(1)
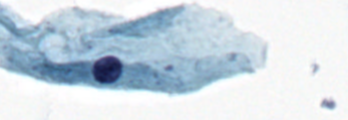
Papanicolaou-stained cervical cytology.
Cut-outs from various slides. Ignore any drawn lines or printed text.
Finding: intermediate squamous cell(s)
Category: normal cellular component
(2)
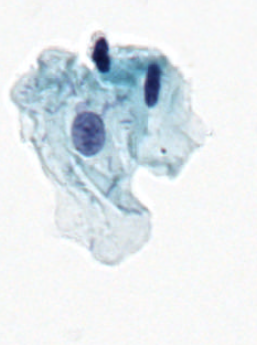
Finding: intermediate squamous cell(s)
Category: normal cellular component
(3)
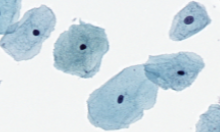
Finding: intermediate squamous cell(s)
Category: normal cellular component
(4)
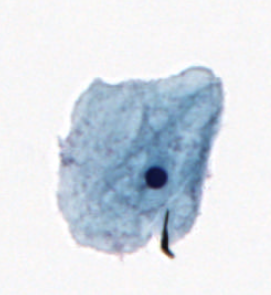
Finding: superficial squamous cell(s)
Category: normal cellular component